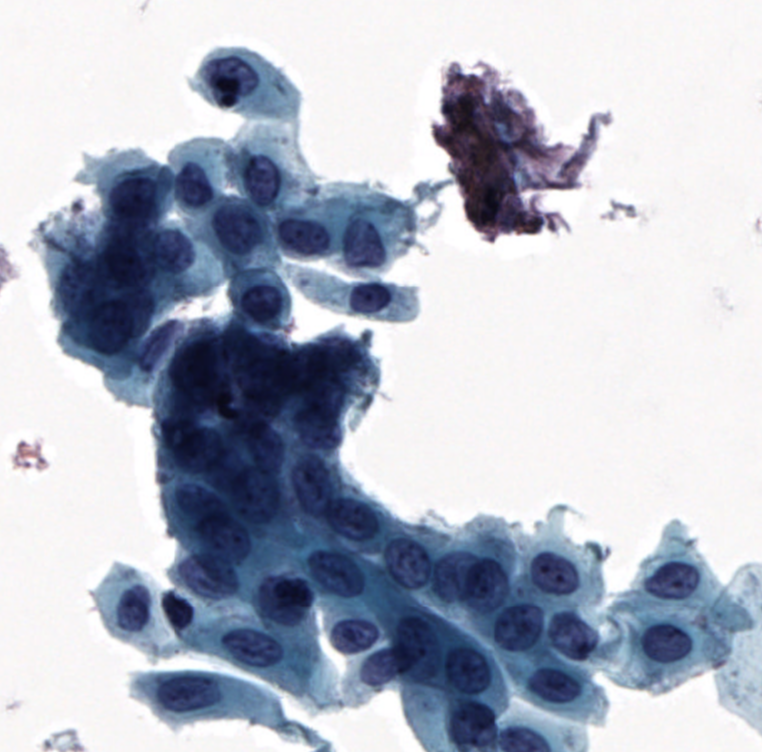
Cervical Pap test under the microscope.
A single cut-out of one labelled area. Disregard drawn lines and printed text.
The finding here is squamous metaplasia.